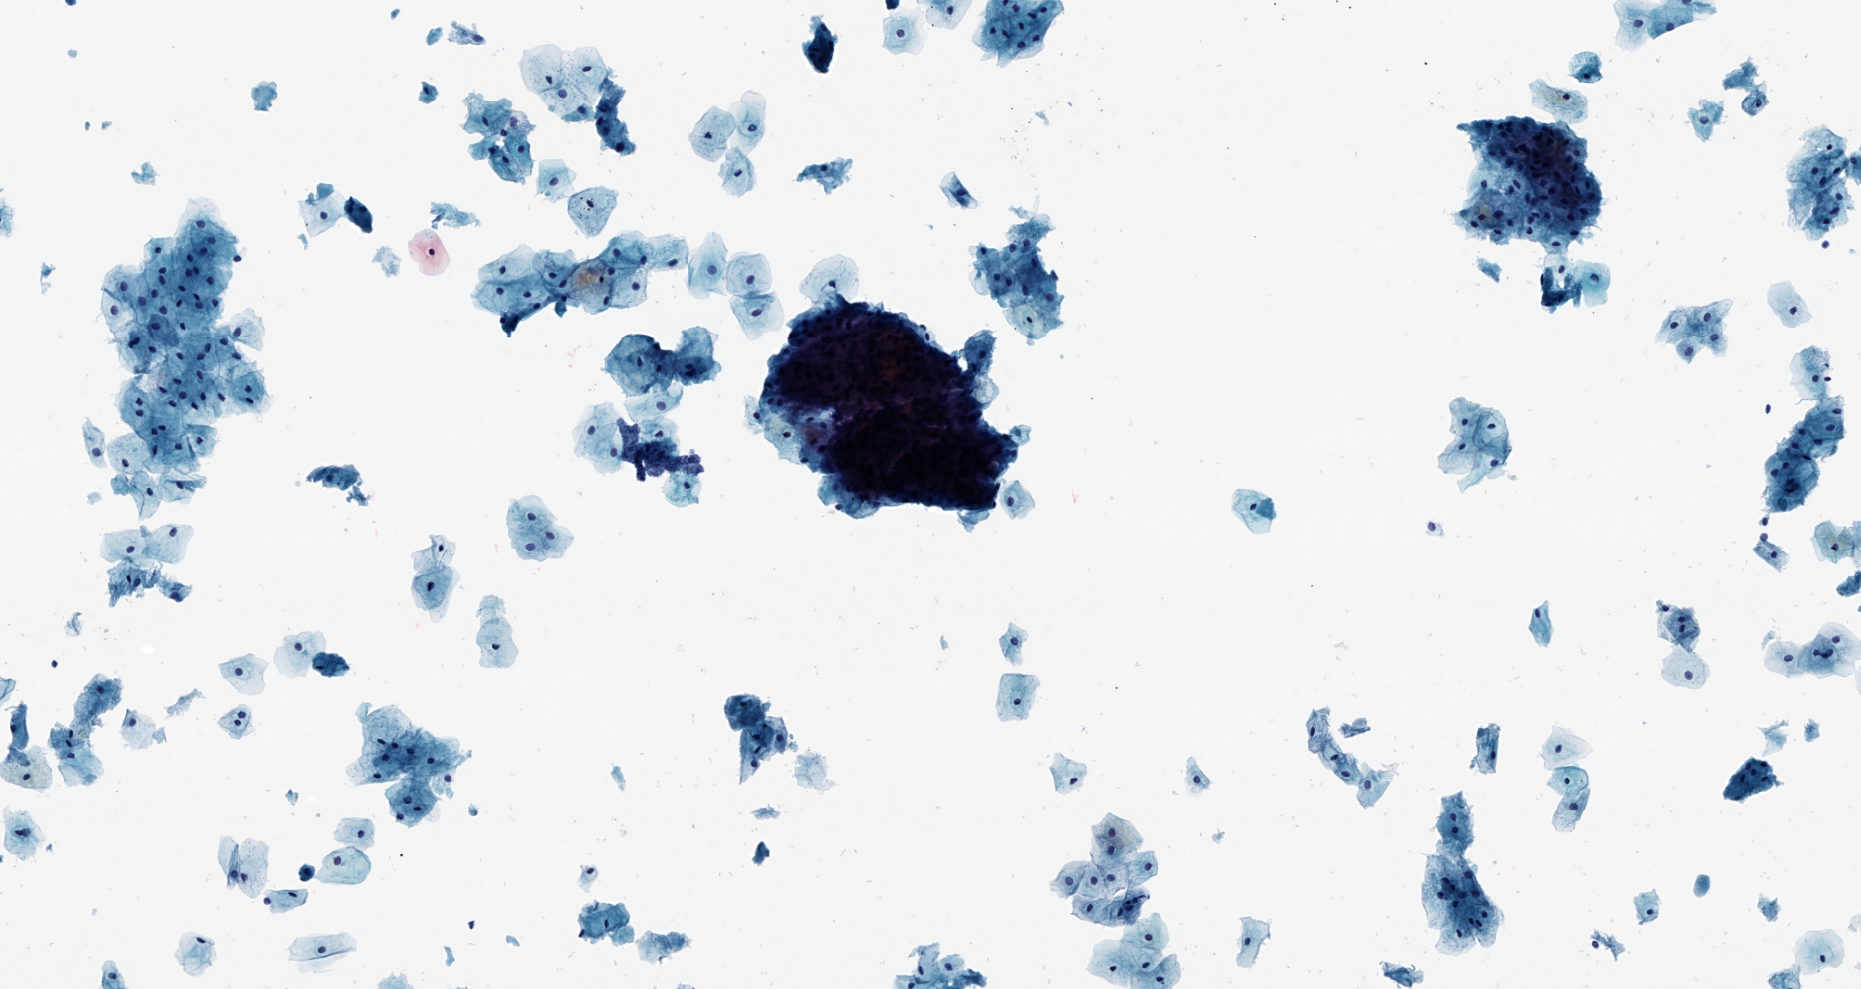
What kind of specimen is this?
Gynecologic cytology (Pap test).
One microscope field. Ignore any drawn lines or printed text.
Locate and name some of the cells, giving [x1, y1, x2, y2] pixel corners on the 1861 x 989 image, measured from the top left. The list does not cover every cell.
Superficial squamous cell(s) at [383, 207, 476, 289]
Intermediate squamous cell(s) at [474, 473, 606, 588]
Superficial squamous cell(s) at [1413, 356, 1544, 518]